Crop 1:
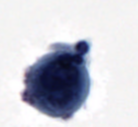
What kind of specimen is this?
Pap test, light microscopy.
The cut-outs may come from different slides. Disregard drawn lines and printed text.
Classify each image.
Atypical squamous cells, cannot exclude HSIL (ASC-H).
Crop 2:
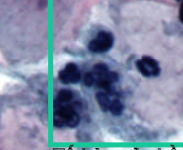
Interpretation: neutrophil(s).
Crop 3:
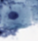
This shows intermediate squamous cell(s).
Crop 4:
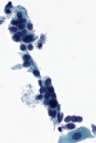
HSIL.
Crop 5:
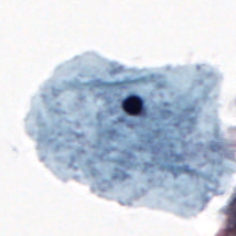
The finding here is shift in flora suggestive of bacterial vaginosis.
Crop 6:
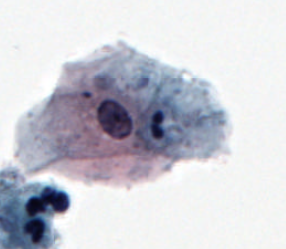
The finding here is intermediate squamous cell(s).